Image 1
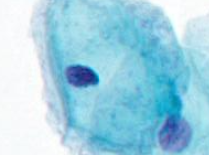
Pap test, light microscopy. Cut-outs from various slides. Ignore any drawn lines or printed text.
Superficial squamous cell(s).
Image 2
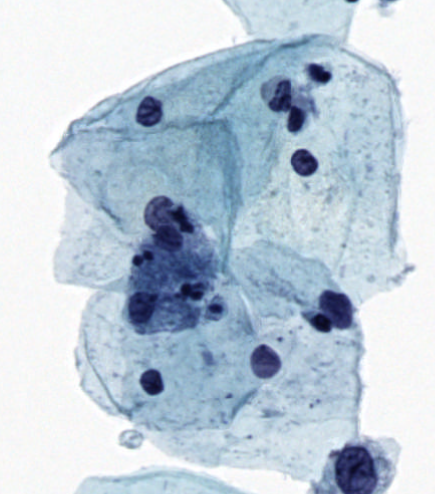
The finding here is intermediate squamous cell(s).
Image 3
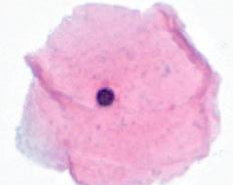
Seen here: superficial squamous cell(s) (category: normal cellular component).
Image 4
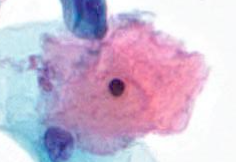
The finding here is superficial squamous cell(s).